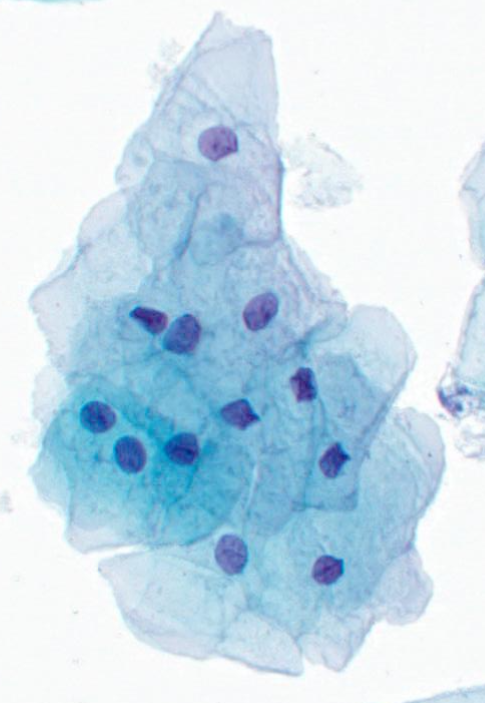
Pap test, light microscopy.
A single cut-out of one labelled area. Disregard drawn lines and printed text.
This shows intermediate squamous cell(s).